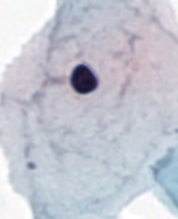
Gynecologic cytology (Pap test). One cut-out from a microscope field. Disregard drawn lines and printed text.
Finding: superficial squamous cell(s)
Category: normal cellular component